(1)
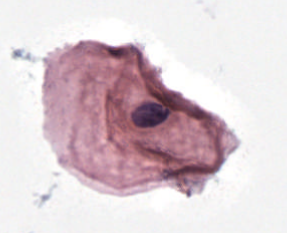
Cervical Pap test under the microscope.
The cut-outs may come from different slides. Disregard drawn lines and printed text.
Superficial squamous cell(s). Category: normal cellular component.
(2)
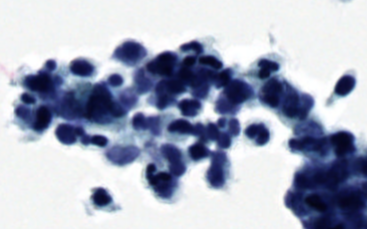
This shows polymorphonuclear neutrophil(s).